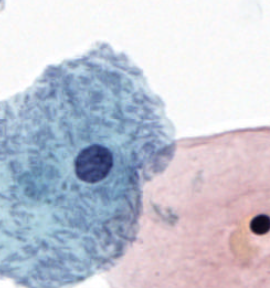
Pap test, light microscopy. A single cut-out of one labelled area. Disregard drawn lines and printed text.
Finding: intermediate squamous cell(s)
Category: normal cellular component